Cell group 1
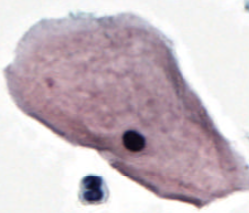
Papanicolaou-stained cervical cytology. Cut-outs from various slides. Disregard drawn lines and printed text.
Superficial squamous cell(s).
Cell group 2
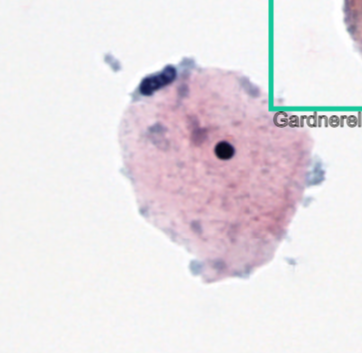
Gardnerella vaginalis (shift in flora suggestive of bacterial vaginosis). Category: organism.
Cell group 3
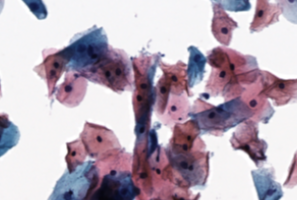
Seen here: fungal organisms morphologically consistent with Candida spp. (category: organism).
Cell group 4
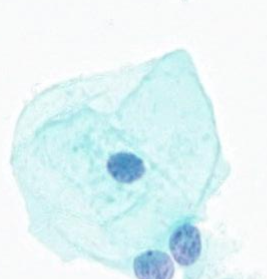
Read as intermediate squamous cell(s).
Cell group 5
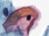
Interpretation: superficial squamous cell(s).